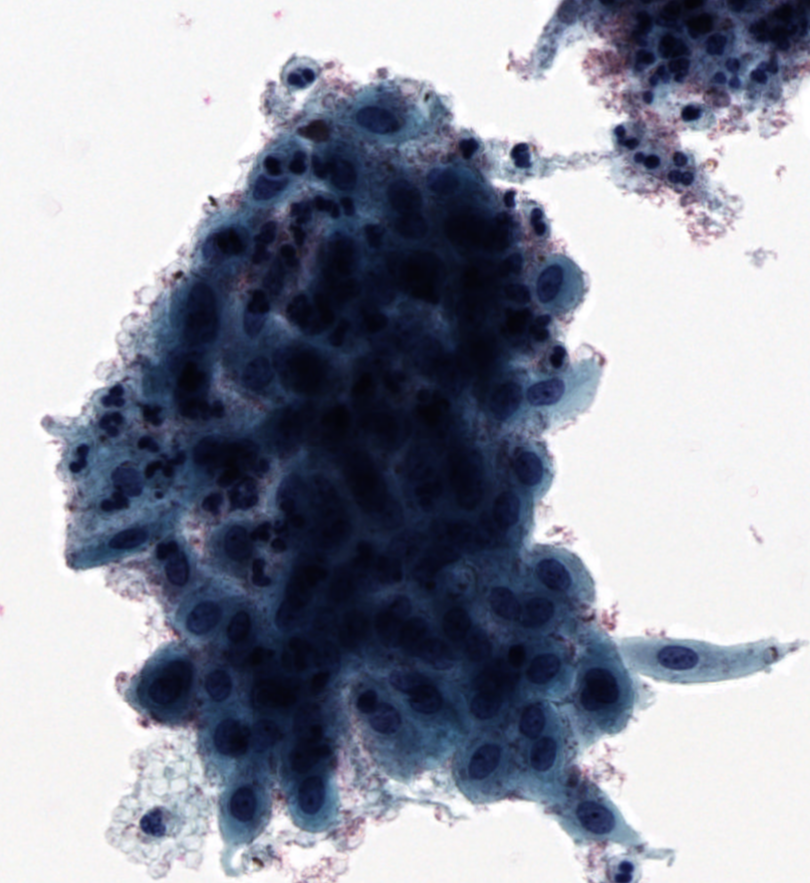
Cervical cytology, Papanicolaou stain.
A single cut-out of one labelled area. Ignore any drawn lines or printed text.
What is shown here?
Interpretation: parabasal cell(s).